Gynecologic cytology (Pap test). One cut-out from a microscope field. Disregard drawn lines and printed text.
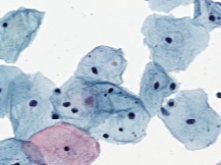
Superficial squamous cell(s).